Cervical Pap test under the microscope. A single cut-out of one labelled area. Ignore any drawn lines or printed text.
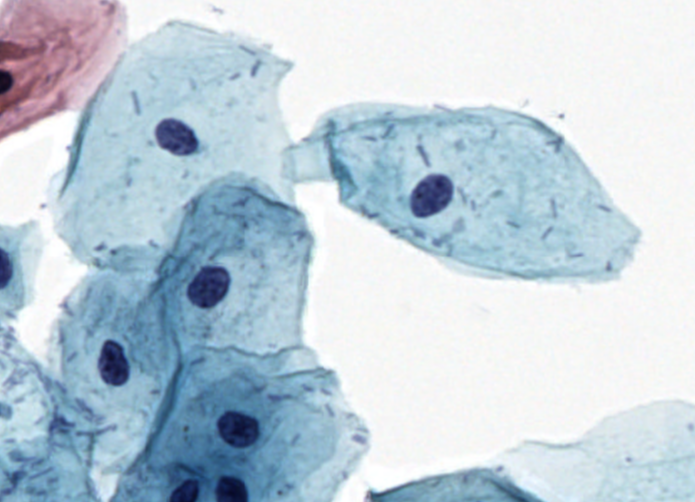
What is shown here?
Interpretation: intermediate squamous cell(s).